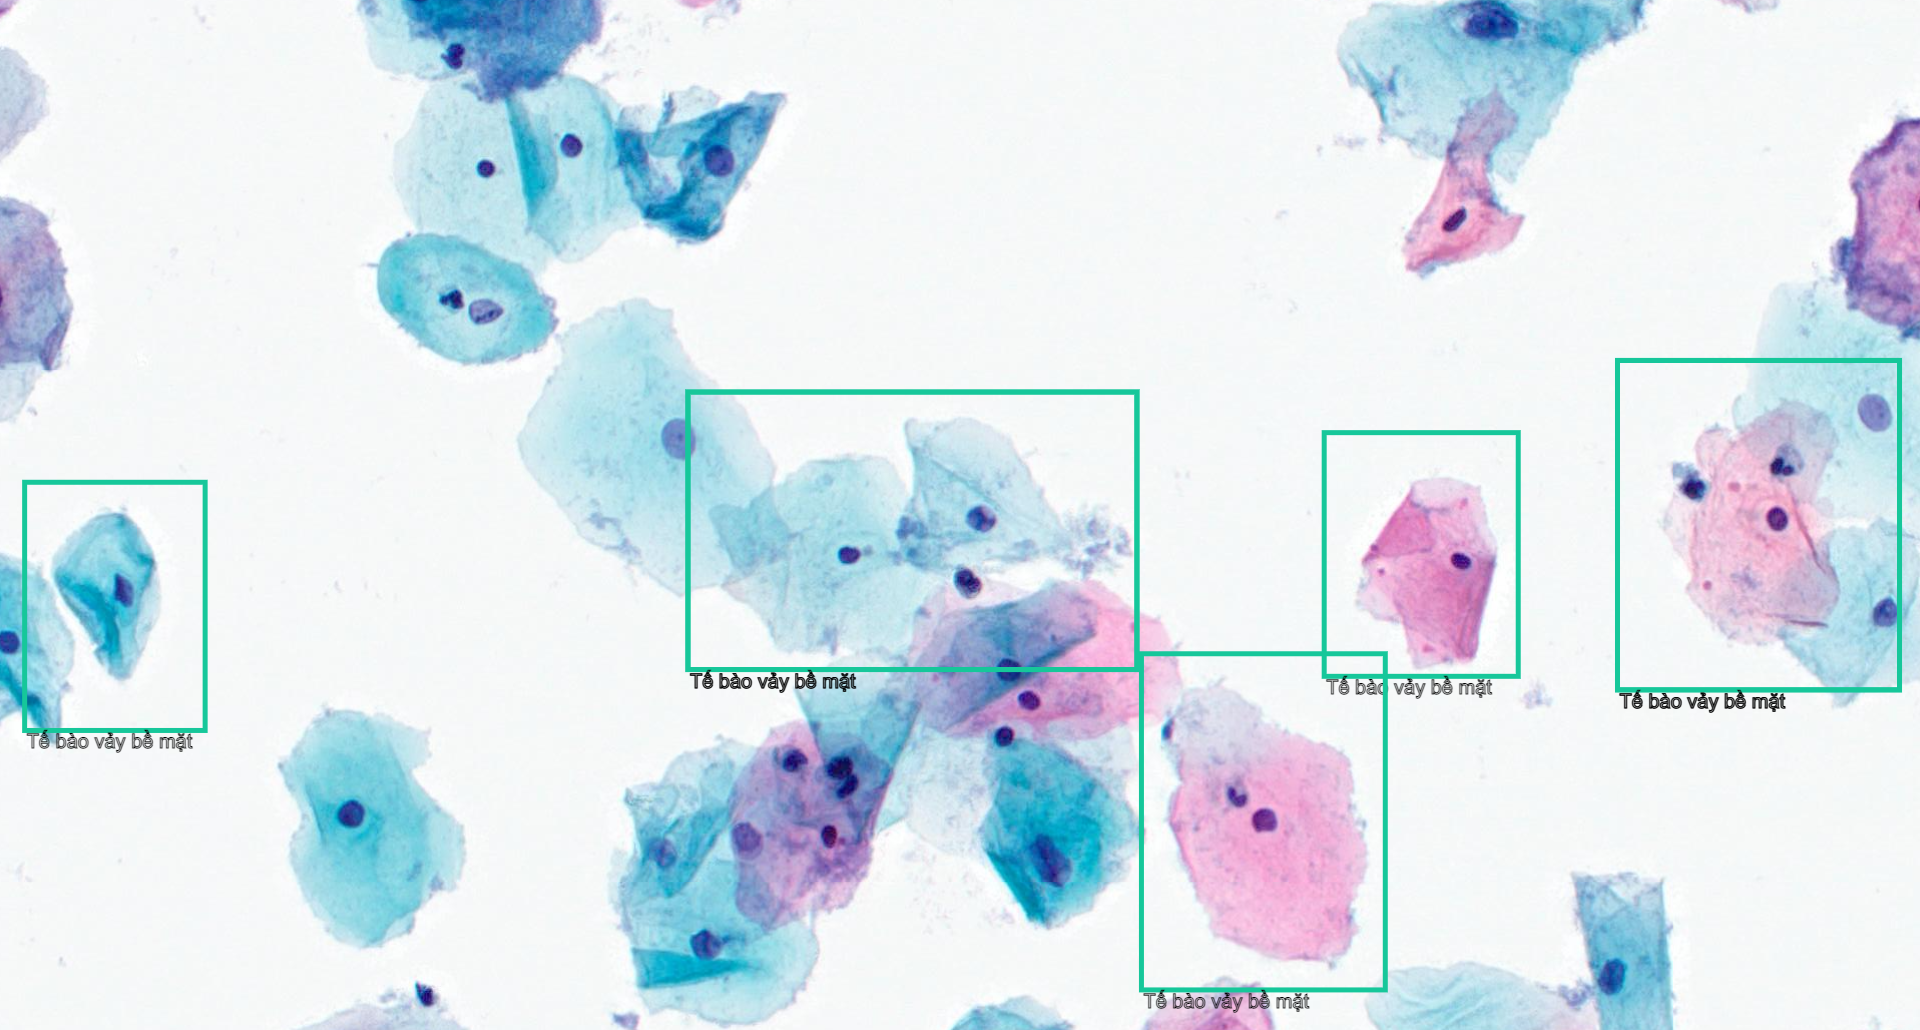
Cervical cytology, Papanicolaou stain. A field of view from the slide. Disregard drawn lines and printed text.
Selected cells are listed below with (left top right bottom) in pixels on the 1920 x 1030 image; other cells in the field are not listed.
- (25 482 205 730): superficial squamous cell(s)
- (228 674 523 974): superficial squamous cell(s)
- (329 209 564 401): intermediate squamous cell(s)
- (476 281 812 615): intermediate squamous cell(s)
- (580 715 941 1030): intermediate squamous cell(s)
- (688 392 1137 670): superficial squamous cell(s)
- (1141 654 1385 990): superficial squamous cell(s)
- (1324 433 1518 676): superficial squamous cell(s)
- (1617 360 1900 690): superficial squamous cell(s)